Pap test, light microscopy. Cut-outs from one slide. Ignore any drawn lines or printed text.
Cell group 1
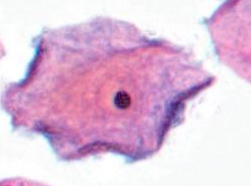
{"finding": "superficial squamous cell(s)", "category": "normal cellular component"}
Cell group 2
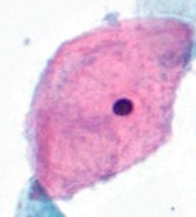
{"finding": "superficial squamous cell(s)", "category": "normal cellular component"}
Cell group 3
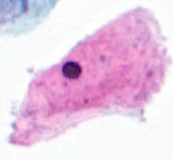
{"finding": "superficial squamous cell(s)", "category": "normal cellular component"}
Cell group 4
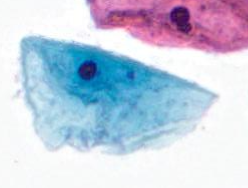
{"finding": "superficial squamous cell(s)", "category": "normal cellular component"}
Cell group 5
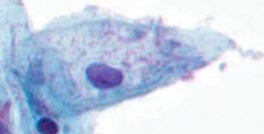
{"finding": "ASC-US", "category": "epithelial cell abnormality, squamous"}
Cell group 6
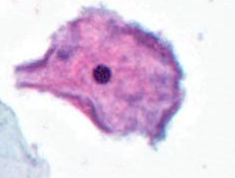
{"finding": "Gardnerella vaginalis", "category": "organism"}
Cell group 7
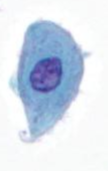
{"finding": "squamous metaplasia", "category": "non-neoplastic finding"}
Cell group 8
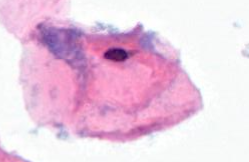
{"finding": "Gardnerella vaginalis", "category": "organism"}